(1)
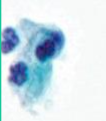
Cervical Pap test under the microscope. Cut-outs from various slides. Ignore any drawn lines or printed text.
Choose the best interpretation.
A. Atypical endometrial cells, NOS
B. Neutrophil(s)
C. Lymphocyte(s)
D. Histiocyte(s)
B. Neutrophil(s)
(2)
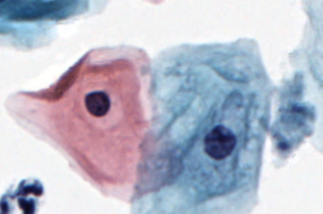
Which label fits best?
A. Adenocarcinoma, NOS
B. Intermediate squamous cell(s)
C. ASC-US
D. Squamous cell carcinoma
B. Intermediate squamous cell(s)
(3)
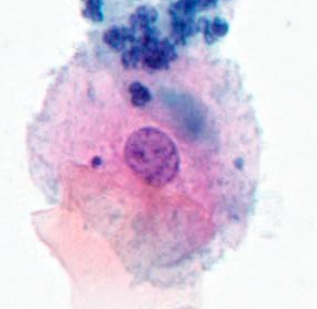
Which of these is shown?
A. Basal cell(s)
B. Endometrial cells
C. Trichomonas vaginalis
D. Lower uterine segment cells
C. Trichomonas vaginalis